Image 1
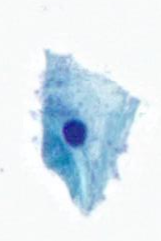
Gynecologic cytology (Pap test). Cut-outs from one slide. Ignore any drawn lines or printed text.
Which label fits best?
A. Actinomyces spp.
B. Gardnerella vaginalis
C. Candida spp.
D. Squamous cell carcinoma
B. Gardnerella vaginalis
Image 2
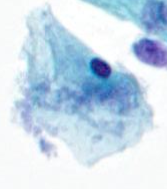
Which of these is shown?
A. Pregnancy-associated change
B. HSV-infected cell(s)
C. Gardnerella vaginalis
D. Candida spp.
C. Gardnerella vaginalis
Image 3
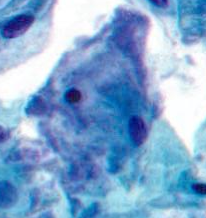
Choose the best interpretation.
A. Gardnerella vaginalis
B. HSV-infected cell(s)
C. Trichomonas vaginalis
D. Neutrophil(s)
A. Gardnerella vaginalis